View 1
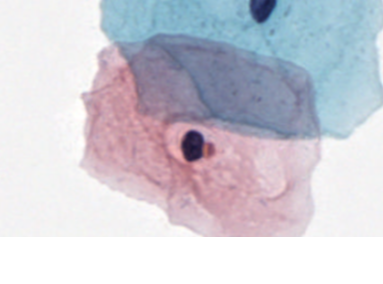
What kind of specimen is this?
Gynecologic cytology (Pap test).
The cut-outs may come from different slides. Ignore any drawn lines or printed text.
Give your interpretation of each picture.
Interpretation: superficial squamous cell(s).
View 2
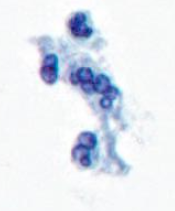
Interpretation: neutrophil(s).
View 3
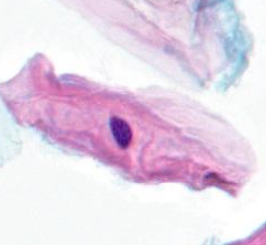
Superficial squamous cell(s). Category: normal cellular component.
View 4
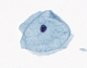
This shows intermediate squamous cell(s).
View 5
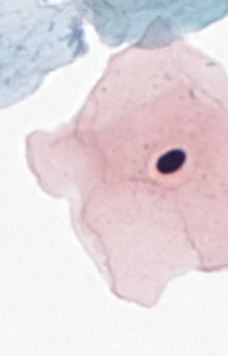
Superficial squamous cell(s).
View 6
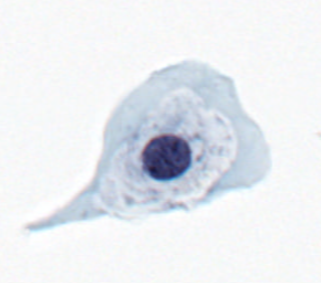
Atypical squamous cells of undetermined significance (ASC-US).